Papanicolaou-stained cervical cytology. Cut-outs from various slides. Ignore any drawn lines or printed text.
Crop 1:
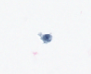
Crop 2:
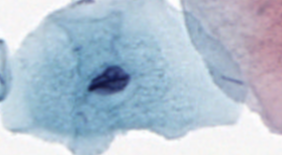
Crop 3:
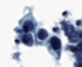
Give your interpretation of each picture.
Crop 1: Trichomonas vaginalis
Crop 2: intermediate squamous cell(s)
Crop 3: atypical squamous cells, cannot exclude HSIL (ASC-H)